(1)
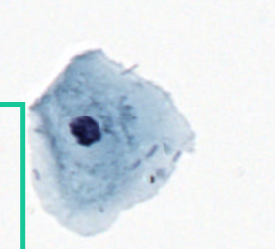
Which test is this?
Gynecologic cytology (Pap test).
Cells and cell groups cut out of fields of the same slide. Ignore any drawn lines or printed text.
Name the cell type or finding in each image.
Intermediate squamous cell(s).
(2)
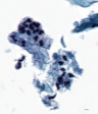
Read as polymorphonuclear neutrophil(s).
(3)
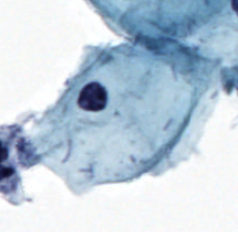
Intermediate squamous cell(s).
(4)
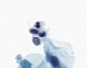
Interpretation: polymorphonuclear neutrophil(s).
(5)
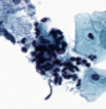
Interpretation: polymorphonuclear neutrophil(s).